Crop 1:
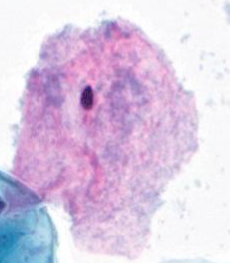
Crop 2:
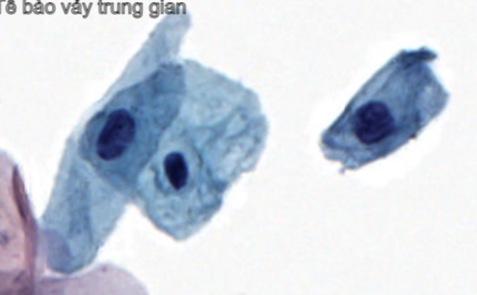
Papanicolaou-stained cervical cytology.
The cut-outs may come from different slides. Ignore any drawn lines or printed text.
Crop 1: Gardnerella vaginalis
Crop 2: intermediate squamous cell(s)